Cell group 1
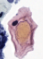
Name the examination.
Gynecologic cytology (Pap test).
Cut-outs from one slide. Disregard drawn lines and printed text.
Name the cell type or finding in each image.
Read as superficial squamous cell(s).
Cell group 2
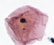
Interpretation: superficial squamous cell(s).
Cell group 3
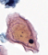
Superficial squamous cell(s).
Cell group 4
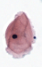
Seen here: superficial squamous cell(s) (category: normal cellular component).
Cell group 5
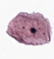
Interpretation: superficial squamous cell(s).